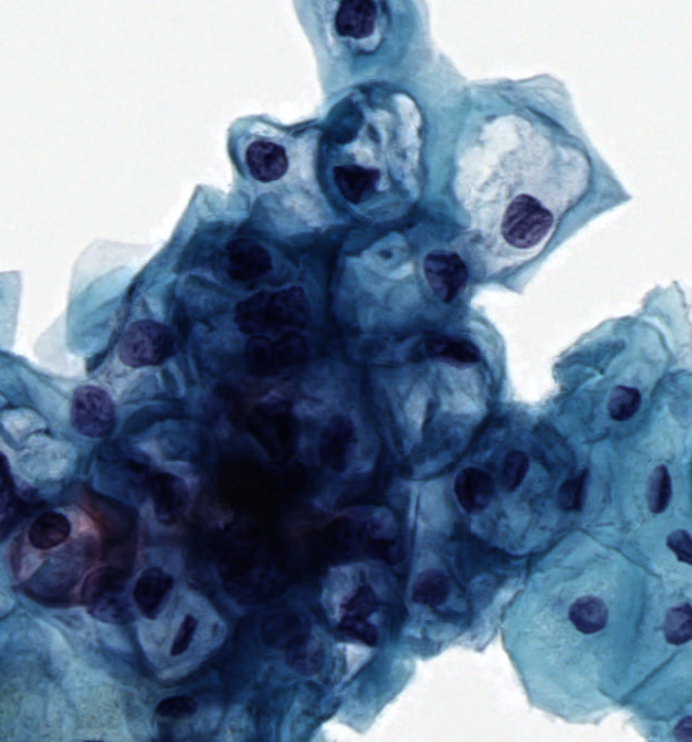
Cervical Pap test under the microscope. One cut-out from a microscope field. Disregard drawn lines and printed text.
Finding: LSIL
Category: epithelial cell abnormality, squamous